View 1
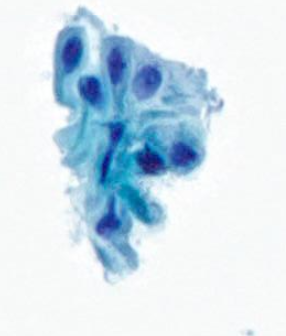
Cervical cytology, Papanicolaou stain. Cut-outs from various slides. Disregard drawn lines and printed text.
Parabasal cell(s).
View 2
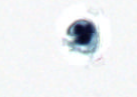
This shows polymorphonuclear neutrophil(s).
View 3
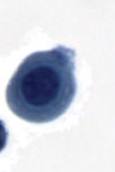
Interpretation: parabasal cell(s).
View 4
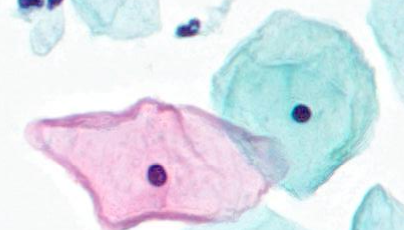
Read as superficial squamous cell(s).
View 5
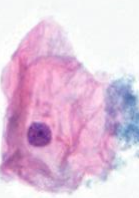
The finding here is superficial squamous cell(s).